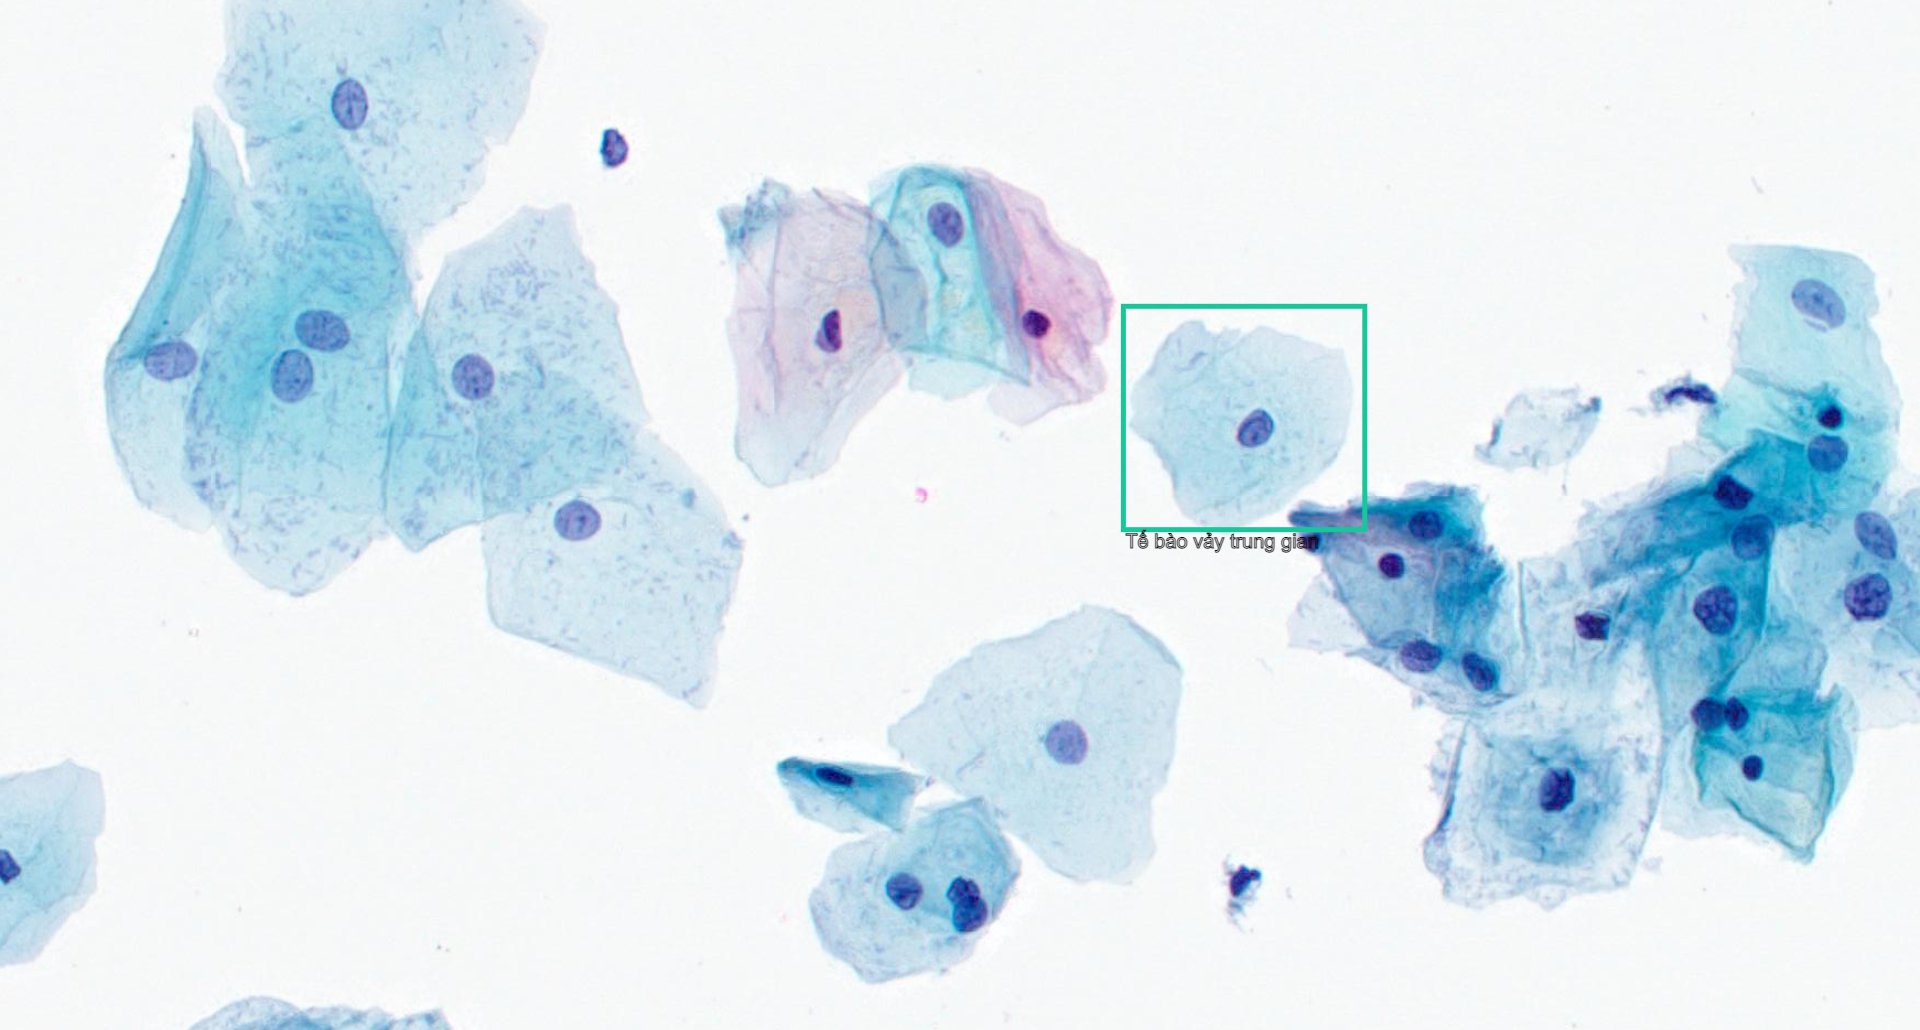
Papanicolaou-stained cervical cytology.
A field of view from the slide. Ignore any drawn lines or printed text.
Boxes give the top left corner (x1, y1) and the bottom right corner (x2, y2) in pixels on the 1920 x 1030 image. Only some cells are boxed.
- x1=79, y1=0, x2=778, y2=712: intermediate squamous cell(s)
- x1=699, y1=157, x2=1114, y2=491: intermediate squamous cell(s)
- x1=774, y1=593, x2=1191, y2=988: intermediate squamous cell(s)
- x1=1123, y1=306, x2=1365, y2=530: intermediate squamous cell(s)
- x1=1281, y1=193, x2=1920, y2=920: intermediate squamous cell(s)